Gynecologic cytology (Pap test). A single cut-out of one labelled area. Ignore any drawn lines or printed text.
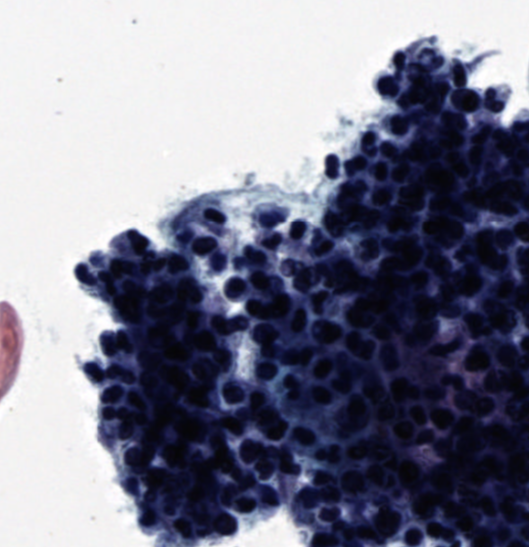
The finding here is endocervical cell(s).